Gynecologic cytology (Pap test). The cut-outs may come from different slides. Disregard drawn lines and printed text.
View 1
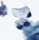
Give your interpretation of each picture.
This shows endocervical cell(s).
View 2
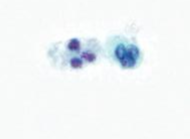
The finding here is polymorphonuclear neutrophil(s).
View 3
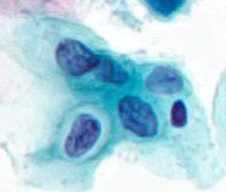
ASC-H.
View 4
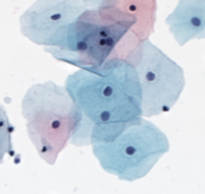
This shows intermediate squamous cell(s).
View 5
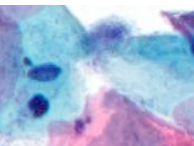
The finding here is Trichomonas vaginalis.